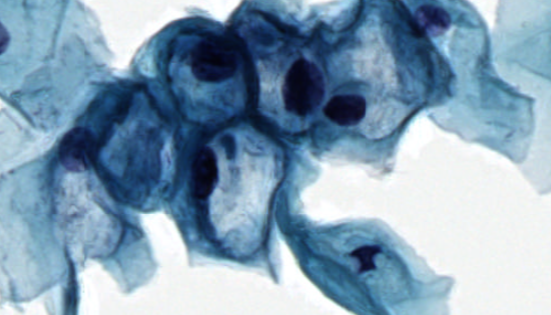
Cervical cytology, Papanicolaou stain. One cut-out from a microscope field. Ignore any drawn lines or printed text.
Seen here: LSIL (category: epithelial cell abnormality, squamous).